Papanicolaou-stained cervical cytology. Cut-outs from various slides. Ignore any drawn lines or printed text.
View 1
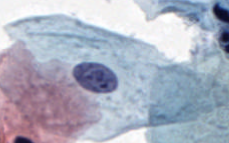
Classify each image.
This shows intermediate squamous cell(s).
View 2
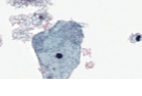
Seen here: superficial squamous cell(s) (category: normal cellular component).
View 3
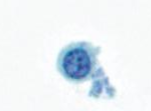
The finding here is basal cell(s).
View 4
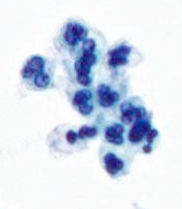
Read as polymorphonuclear neutrophil(s).
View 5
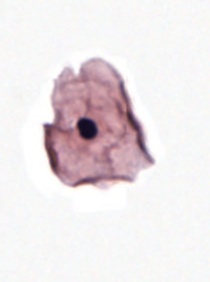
This shows superficial squamous cell(s).
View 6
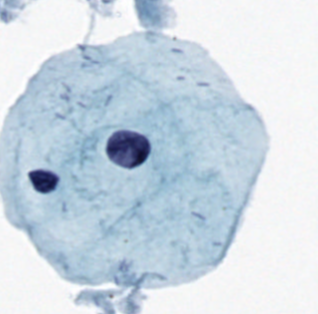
Interpretation: intermediate squamous cell(s).